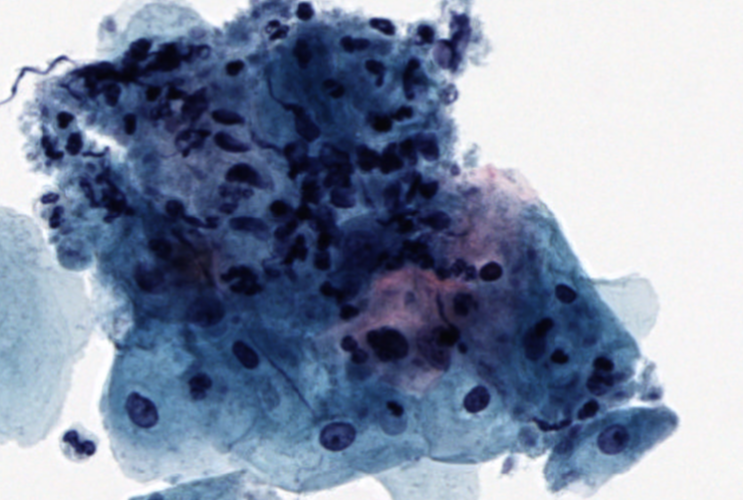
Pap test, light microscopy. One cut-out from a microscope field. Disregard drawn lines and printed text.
Seen here: squamous cell(s) with repair (category: non-neoplastic finding).